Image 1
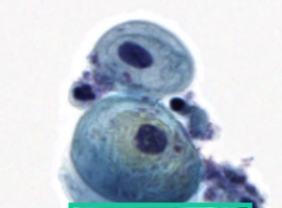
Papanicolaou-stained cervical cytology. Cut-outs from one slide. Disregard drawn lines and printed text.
{"finding": "parabasal cell(s)", "category": "normal cellular component"}
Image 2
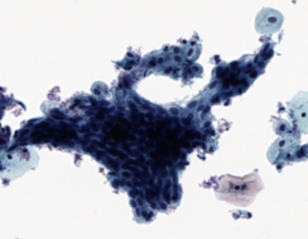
{"finding": "HSIL", "category": "epithelial cell abnormality, squamous"}
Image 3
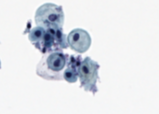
{"finding": "parabasal cell(s)", "category": "normal cellular component"}
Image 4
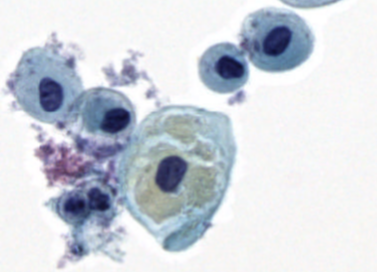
{"finding": "parabasal cell(s)", "category": "normal cellular component"}